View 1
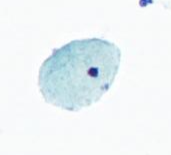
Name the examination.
Cervical cytology, Papanicolaou stain.
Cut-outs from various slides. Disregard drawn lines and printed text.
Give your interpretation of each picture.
Superficial squamous cell(s). Category: normal cellular component.
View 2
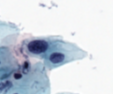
Seen here: low-grade squamous intraepithelial lesion (LSIL) (category: epithelial cell abnormality, squamous).
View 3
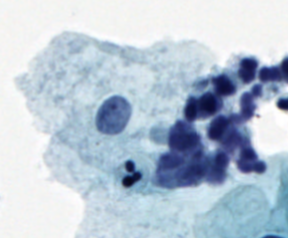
Seen here: intermediate squamous cell(s) (category: normal cellular component).
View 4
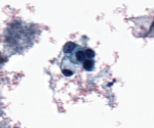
The finding here is endocervical adenocarcinoma.
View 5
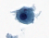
Parabasal cell(s).
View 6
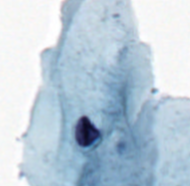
Seen here: superficial squamous cell(s) (category: normal cellular component).